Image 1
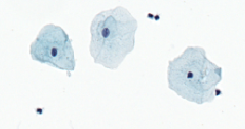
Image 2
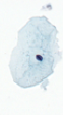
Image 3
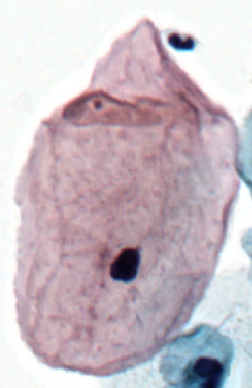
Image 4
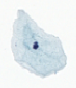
Cervical cytology, Papanicolaou stain.
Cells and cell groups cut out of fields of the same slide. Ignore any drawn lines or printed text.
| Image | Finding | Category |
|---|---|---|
| 1 | intermediate squamous cell(s) | normal cellular component |
| 2 | superficial squamous cell(s) | normal cellular component |
| 3 | superficial squamous cell(s) | normal cellular component |
| 4 | superficial squamous cell(s) | normal cellular component |